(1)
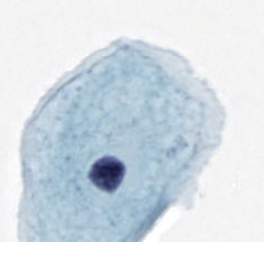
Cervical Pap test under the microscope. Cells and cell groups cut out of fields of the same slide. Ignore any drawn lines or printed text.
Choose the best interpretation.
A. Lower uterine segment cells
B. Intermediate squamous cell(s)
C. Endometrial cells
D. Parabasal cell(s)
B. Intermediate squamous cell(s)
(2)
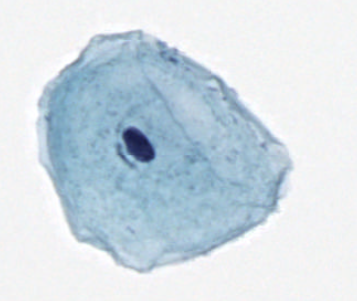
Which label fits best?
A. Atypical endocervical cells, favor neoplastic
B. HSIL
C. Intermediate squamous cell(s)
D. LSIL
C. Intermediate squamous cell(s)
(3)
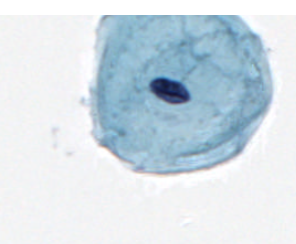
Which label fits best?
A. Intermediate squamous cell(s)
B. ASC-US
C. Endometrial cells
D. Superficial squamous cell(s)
A. Intermediate squamous cell(s)